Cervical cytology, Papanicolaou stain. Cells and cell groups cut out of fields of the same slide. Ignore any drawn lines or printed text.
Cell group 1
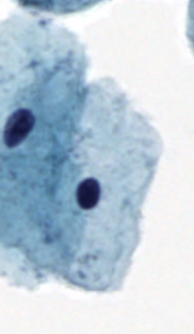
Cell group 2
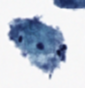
Cell group 1: superficial squamous cell(s)
Cell group 2: Gardnerella vaginalis (shift in flora suggestive of bacterial vaginosis)